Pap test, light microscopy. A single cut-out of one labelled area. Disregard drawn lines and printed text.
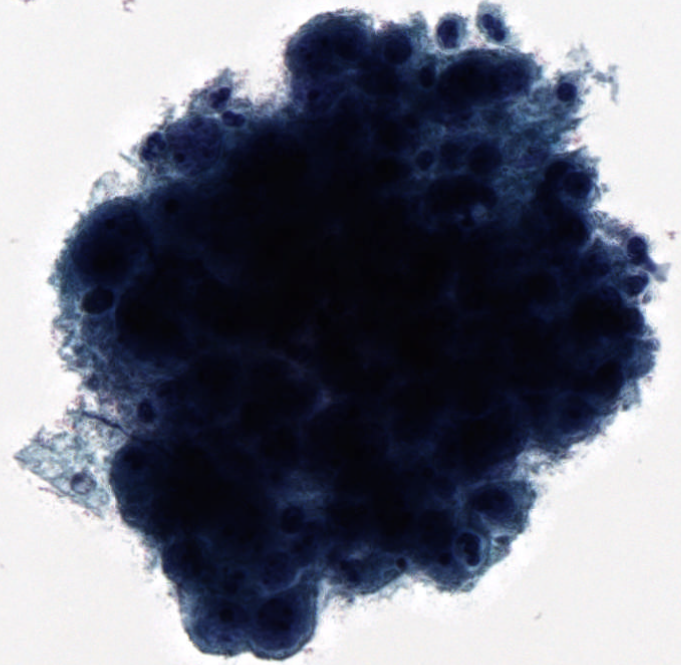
Finding: adenocarcinoma, NOS
Category: epithelial cell abnormality, glandular